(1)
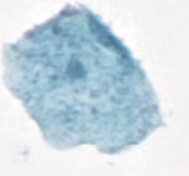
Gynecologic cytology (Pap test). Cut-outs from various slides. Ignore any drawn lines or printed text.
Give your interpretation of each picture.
Superficial squamous cell(s). Category: normal cellular component.
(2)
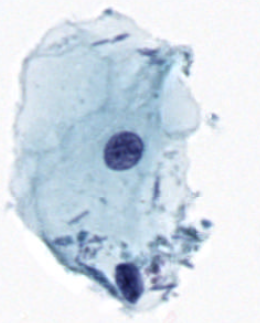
Interpretation: intermediate squamous cell(s).
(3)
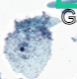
Gardnerella vaginalis. Category: organism.
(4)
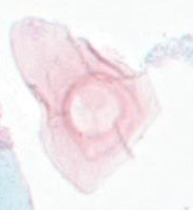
Read as superficial squamous cell(s).